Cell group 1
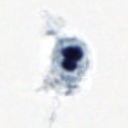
Gynecologic cytology (Pap test).
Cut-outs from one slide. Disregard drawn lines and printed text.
{"finding": "neutrophil(s)"}
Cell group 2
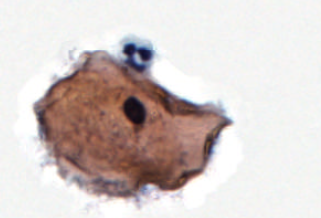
{"finding": "superficial squamous cell(s)", "category": "normal cellular component"}